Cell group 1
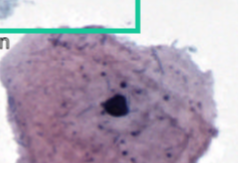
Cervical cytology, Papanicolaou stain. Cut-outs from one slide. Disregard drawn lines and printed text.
Read as superficial squamous cell(s).
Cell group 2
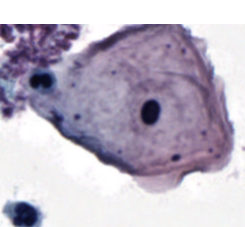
Seen here: superficial squamous cell(s) (category: normal cellular component).
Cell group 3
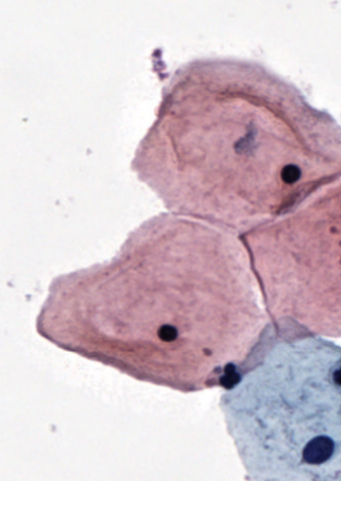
Superficial squamous cell(s). Category: normal cellular component.
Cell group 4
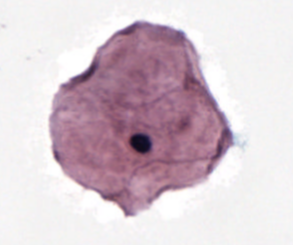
Superficial squamous cell(s).